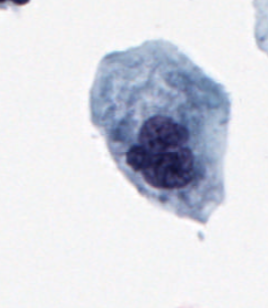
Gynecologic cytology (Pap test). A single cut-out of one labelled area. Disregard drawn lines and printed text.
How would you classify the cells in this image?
Interpretation: atypical squamous cells of undetermined significance (ASC-US).